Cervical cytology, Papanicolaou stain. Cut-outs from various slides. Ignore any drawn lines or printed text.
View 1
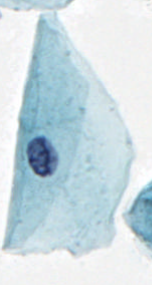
{"finding": "intermediate squamous cell(s)", "category": "normal cellular component"}
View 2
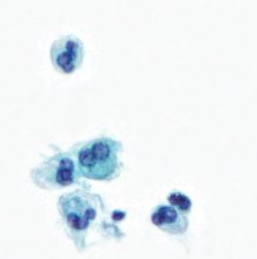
{"finding": "neutrophil(s)"}
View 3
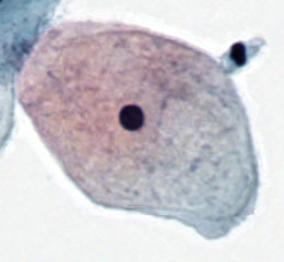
{"finding": "superficial squamous cell(s)", "category": "normal cellular component"}